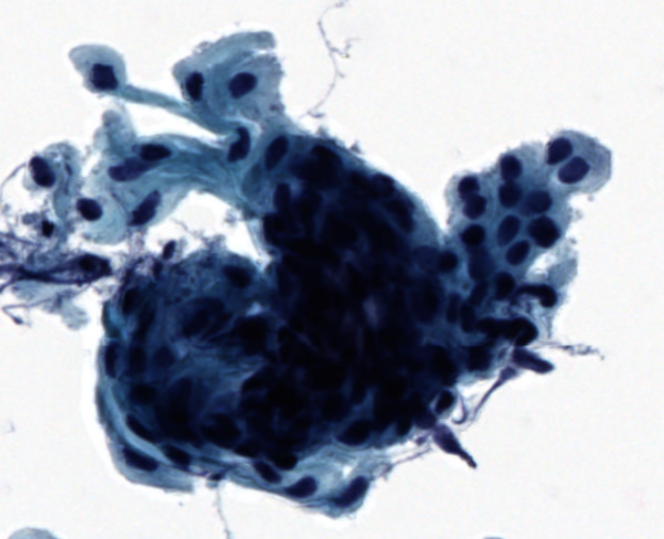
Papanicolaou-stained cervical cytology.
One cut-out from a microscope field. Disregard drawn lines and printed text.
{"finding": "endocervical cell(s)", "category": "normal cellular component"}